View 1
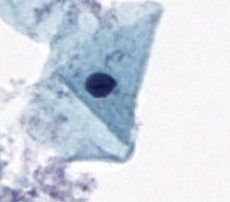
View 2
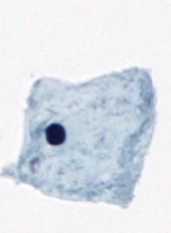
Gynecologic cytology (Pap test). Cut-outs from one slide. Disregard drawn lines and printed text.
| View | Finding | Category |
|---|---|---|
| 1 | intermediate squamous cell(s) | normal cellular component |
| 2 | intermediate squamous cell(s) | normal cellular component |